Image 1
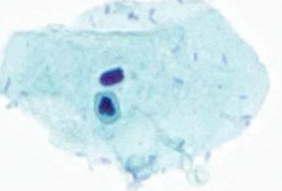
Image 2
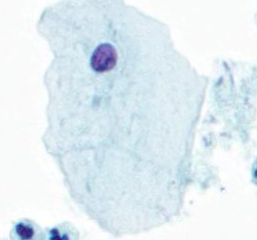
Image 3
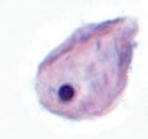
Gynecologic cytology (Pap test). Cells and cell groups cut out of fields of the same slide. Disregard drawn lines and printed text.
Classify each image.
Image 1: superficial squamous cell(s)
Image 2: intermediate squamous cell(s)
Image 3: superficial squamous cell(s)